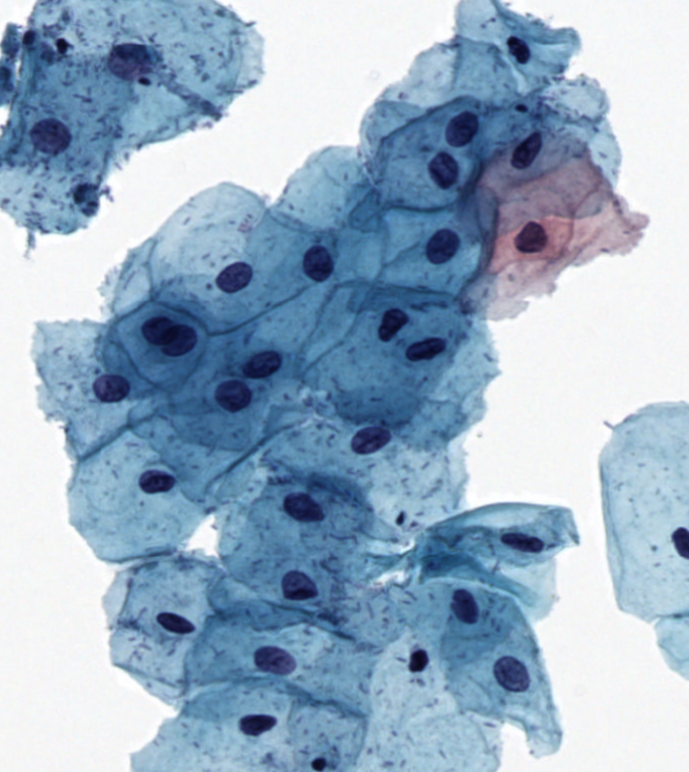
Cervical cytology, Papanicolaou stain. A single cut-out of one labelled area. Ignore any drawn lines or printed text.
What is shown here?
Intermediate squamous cell(s).